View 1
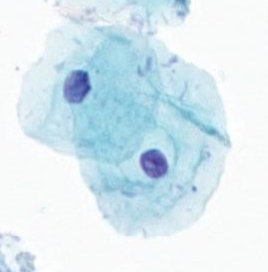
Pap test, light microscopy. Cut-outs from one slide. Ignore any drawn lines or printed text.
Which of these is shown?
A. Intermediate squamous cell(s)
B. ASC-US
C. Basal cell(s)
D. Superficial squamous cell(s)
A. Intermediate squamous cell(s)
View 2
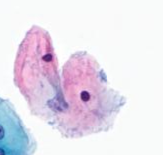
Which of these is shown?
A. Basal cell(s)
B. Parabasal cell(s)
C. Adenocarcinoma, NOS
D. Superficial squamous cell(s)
D. Superficial squamous cell(s)